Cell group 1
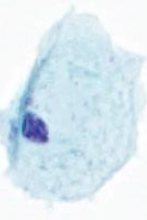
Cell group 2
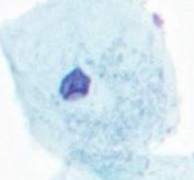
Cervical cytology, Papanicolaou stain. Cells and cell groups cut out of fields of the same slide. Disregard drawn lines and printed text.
Cell group 1: superficial squamous cell(s)
Cell group 2: superficial squamous cell(s)